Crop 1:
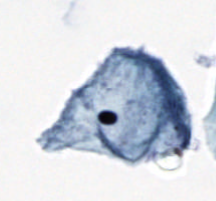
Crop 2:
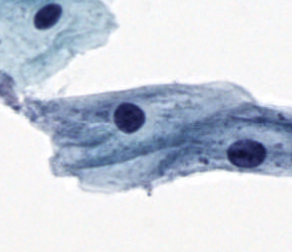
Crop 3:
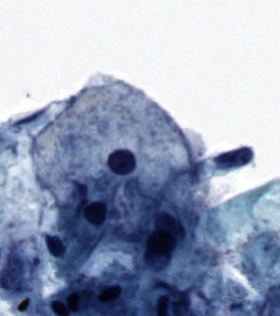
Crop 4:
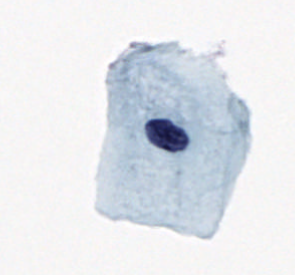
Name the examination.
Cervical Pap test under the microscope.
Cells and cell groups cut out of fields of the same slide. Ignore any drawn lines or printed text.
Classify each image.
Crop 1: superficial squamous cell(s)
Crop 2: shift in flora suggestive of bacterial vaginosis
Crop 3: shift in flora suggestive of bacterial vaginosis
Crop 4: intermediate squamous cell(s)